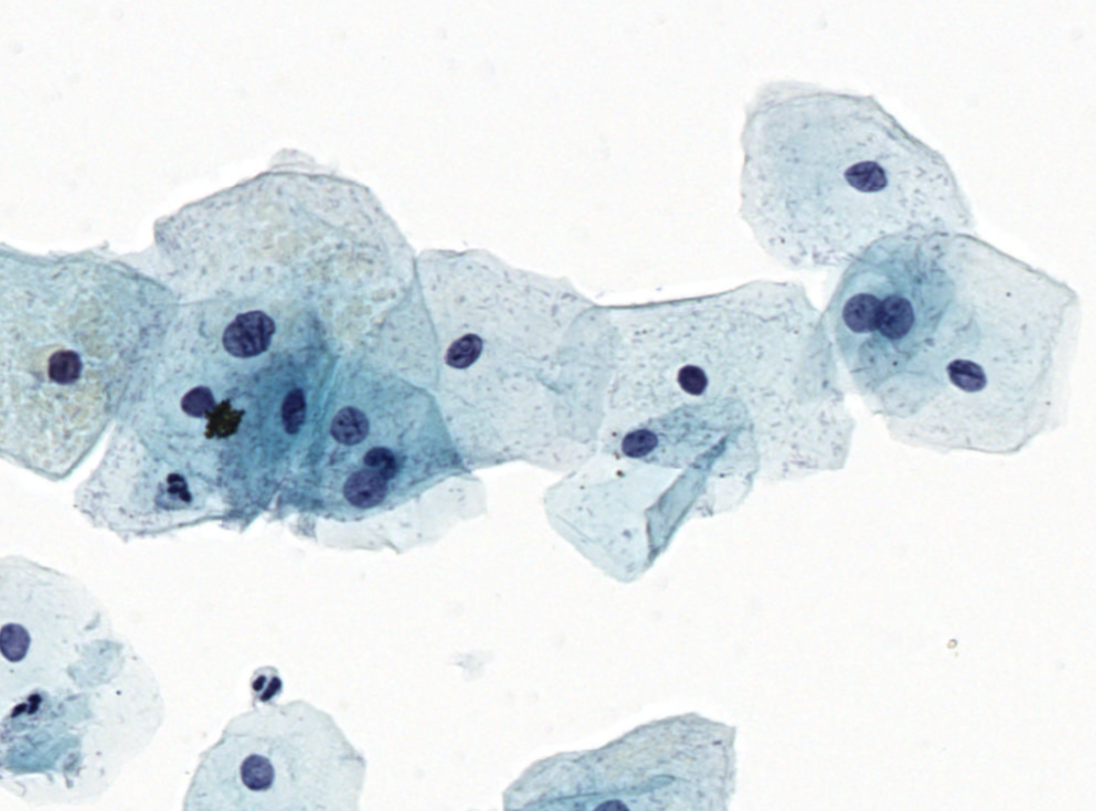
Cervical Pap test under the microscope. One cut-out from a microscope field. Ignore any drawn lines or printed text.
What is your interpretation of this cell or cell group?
Interpretation: intermediate squamous cell(s).